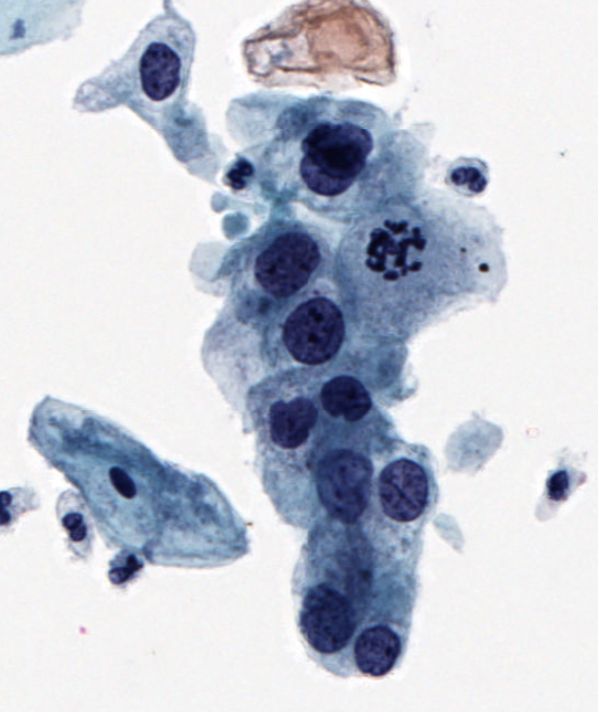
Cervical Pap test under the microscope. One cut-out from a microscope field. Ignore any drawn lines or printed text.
Read as ASC-H.